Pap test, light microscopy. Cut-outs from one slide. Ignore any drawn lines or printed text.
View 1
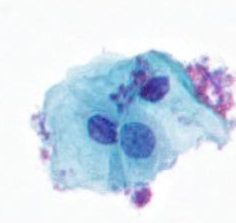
Atypical squamous cells of undetermined significance (ASC-US). Category: epithelial cell abnormality, squamous.
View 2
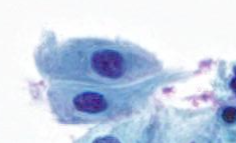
Interpretation: atypical squamous cells of undetermined significance (ASC-US).